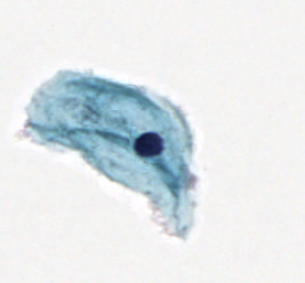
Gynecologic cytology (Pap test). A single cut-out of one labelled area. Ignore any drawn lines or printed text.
Read as superficial squamous cell(s).